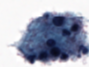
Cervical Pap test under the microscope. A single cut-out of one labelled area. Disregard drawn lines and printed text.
Seen here: Gardnerella vaginalis (category: organism).